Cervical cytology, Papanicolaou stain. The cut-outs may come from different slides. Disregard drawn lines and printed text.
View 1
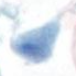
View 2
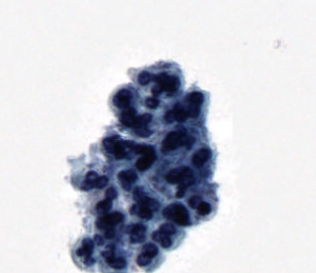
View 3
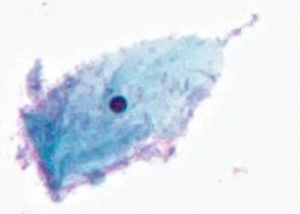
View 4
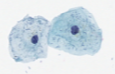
View 1: Trichomonas vaginalis
View 2: neutrophil(s)
View 3: shift in flora suggestive of bacterial vaginosis
View 4: intermediate squamous cell(s)